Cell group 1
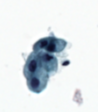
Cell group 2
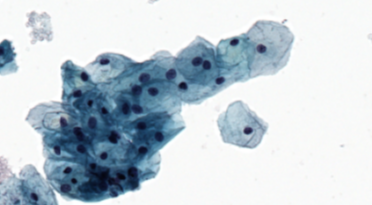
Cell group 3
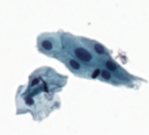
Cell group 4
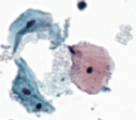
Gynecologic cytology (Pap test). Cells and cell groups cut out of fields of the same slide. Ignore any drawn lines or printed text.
Cell group 1: intermediate squamous cell(s)
Cell group 2: intermediate squamous cell(s)
Cell group 3: squamous metaplasia
Cell group 4: superficial squamous cell(s)